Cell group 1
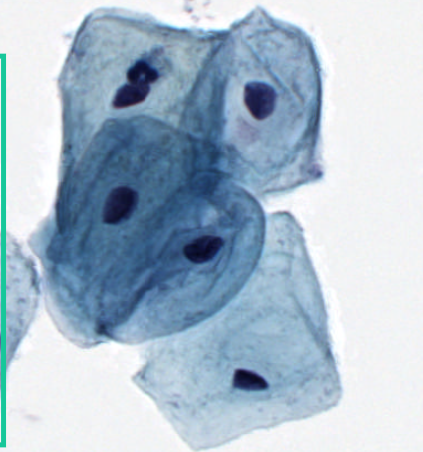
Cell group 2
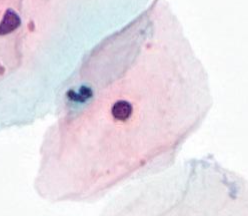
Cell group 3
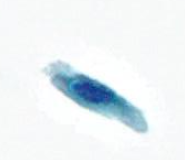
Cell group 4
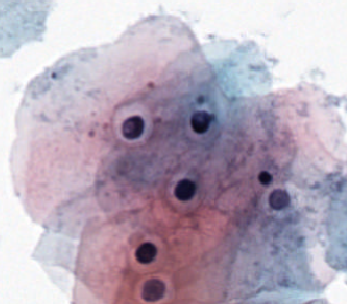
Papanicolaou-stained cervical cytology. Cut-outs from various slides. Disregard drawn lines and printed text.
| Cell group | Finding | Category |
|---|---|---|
| 1 | intermediate squamous cell(s) | normal cellular component |
| 2 | superficial squamous cell(s) | normal cellular component |
| 3 | squamous metaplasia | non-neoplastic finding |
| 4 | squamous cell(s) with repair | non-neoplastic finding |